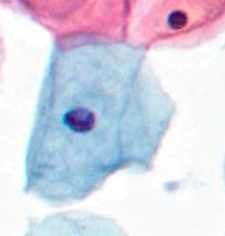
Pap test, light microscopy.
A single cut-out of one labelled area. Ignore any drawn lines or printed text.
{"finding": "intermediate squamous cell(s)", "category": "normal cellular component"}